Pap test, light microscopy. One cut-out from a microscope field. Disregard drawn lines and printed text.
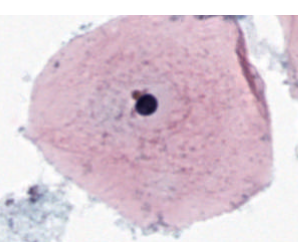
This shows superficial squamous cell(s).